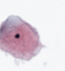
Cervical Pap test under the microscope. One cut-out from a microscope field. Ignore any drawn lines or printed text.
Finding: superficial squamous cell(s)
Category: normal cellular component